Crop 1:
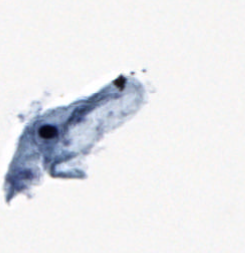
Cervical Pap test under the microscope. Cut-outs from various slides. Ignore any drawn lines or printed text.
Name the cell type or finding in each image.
This shows intermediate squamous cell(s).
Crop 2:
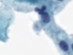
Trichomonas vaginalis. Category: organism.
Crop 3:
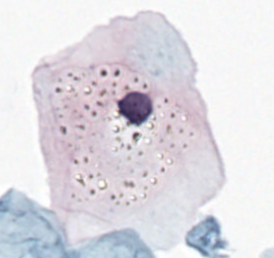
The finding here is superficial squamous cell(s).
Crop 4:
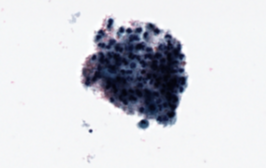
The finding here is neutrophil(s).